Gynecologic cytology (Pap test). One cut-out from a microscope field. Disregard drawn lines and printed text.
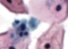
Seen here: Trichomonas vaginalis (category: organism).